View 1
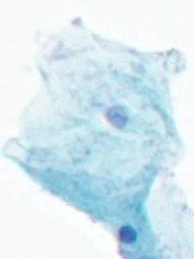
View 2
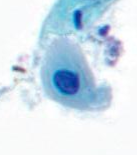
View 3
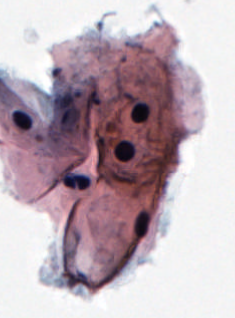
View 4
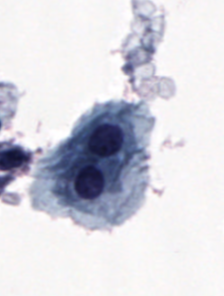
Cervical cytology, Papanicolaou stain.
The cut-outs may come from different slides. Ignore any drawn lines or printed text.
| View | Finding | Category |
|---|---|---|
| 1 | superficial squamous cell(s) | normal cellular component |
| 2 | squamous metaplasia | non-neoplastic finding |
| 3 | superficial squamous cell(s) | normal cellular component |
| 4 | parabasal cell(s) | normal cellular component |